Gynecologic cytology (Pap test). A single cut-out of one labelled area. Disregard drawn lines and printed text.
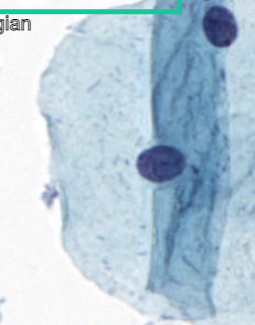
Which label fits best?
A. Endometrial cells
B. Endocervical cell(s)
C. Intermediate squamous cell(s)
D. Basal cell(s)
C. Intermediate squamous cell(s)